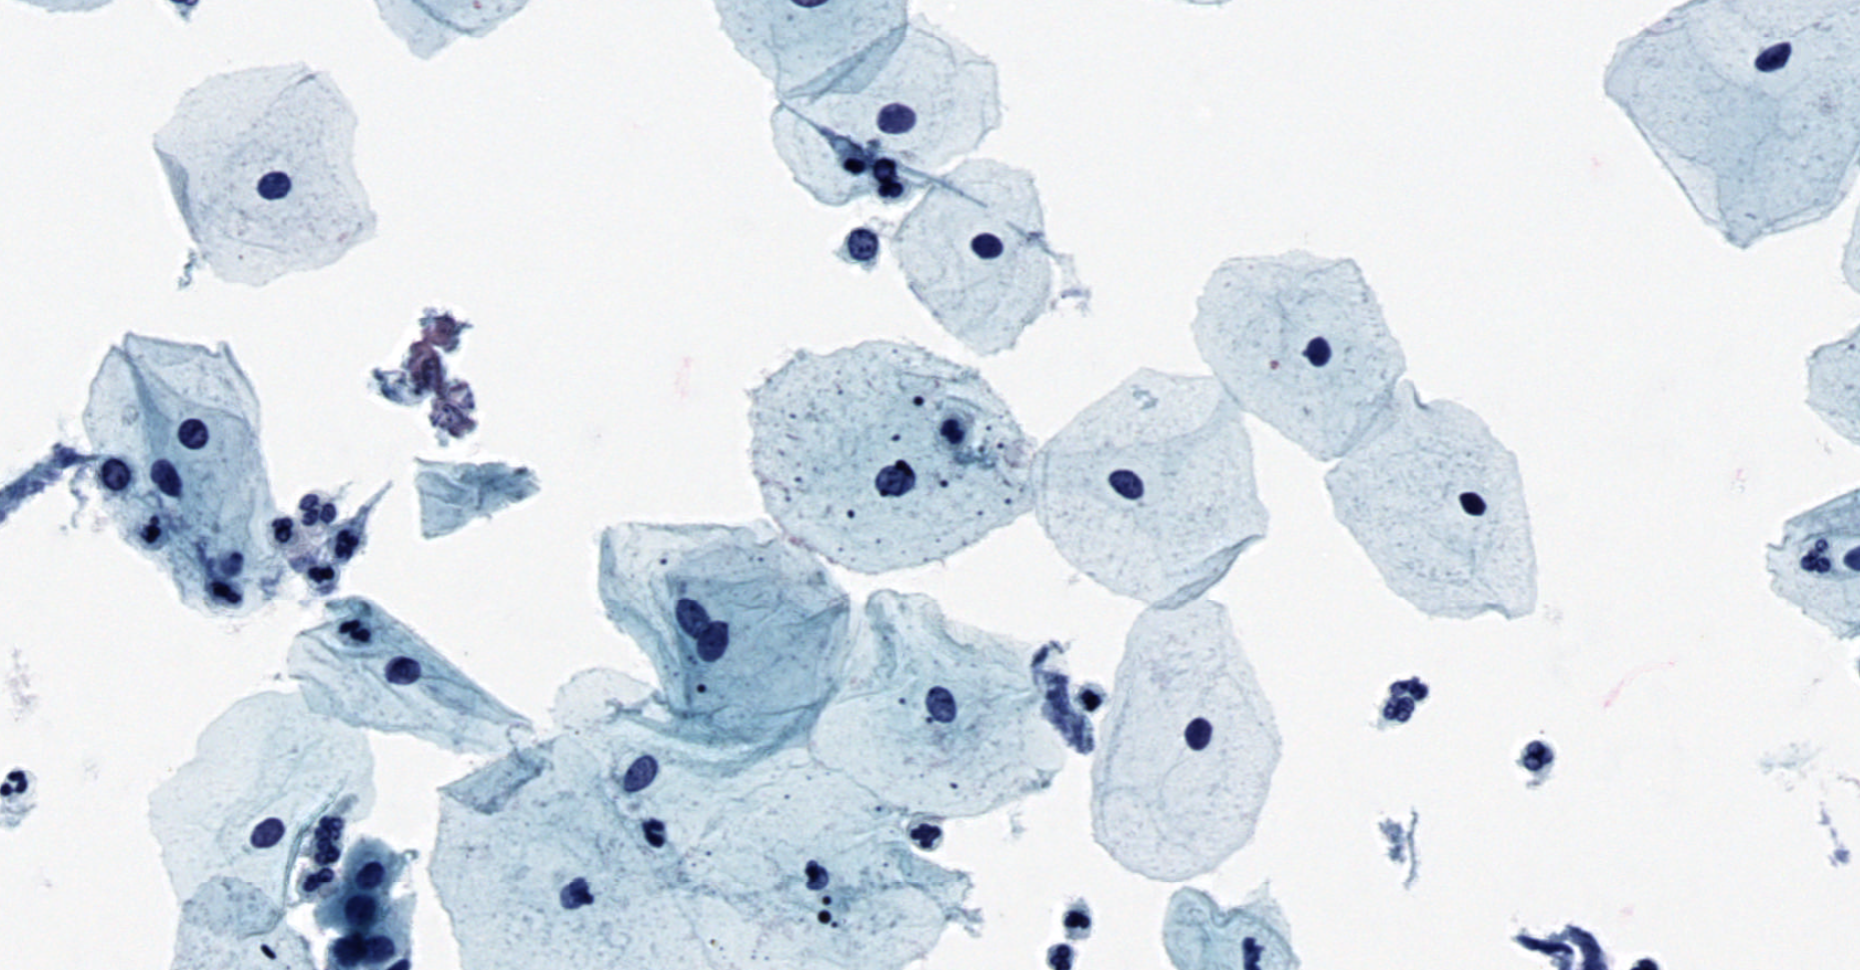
Papanicolaou-stained cervical cytology.
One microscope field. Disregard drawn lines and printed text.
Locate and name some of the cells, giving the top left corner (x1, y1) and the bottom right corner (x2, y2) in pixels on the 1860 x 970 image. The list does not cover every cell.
Intermediate squamous cell(s) at x1=65, y1=353, x2=428, y2=930
Intermediate squamous cell(s) at x1=92, y1=60, x2=474, y2=300
Intermediate squamous cell(s) at x1=437, y1=348, x2=1180, y2=952
Intermediate squamous cell(s) at x1=739, y1=21, x2=1134, y2=318
Superficial squamous cell(s) at x1=1219, y1=250, x2=1600, y2=643
Polymorphonuclear neutrophil(s) at x1=1377, y1=681, x2=1639, y2=853
Intermediate squamous cell(s) at x1=1584, y1=0, x2=1860, y2=278